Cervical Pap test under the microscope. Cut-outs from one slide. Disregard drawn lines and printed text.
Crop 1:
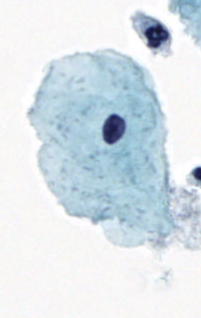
{"finding": "superficial squamous cell(s)", "category": "normal cellular component"}
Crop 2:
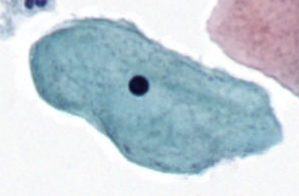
{"finding": "superficial squamous cell(s)", "category": "normal cellular component"}
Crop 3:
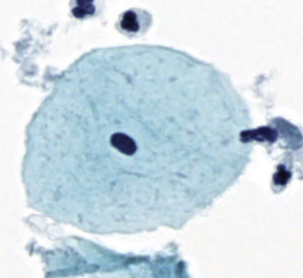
{"finding": "superficial squamous cell(s)", "category": "normal cellular component"}
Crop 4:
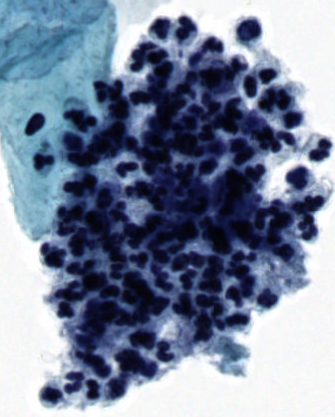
{"finding": "neutrophil(s)"}